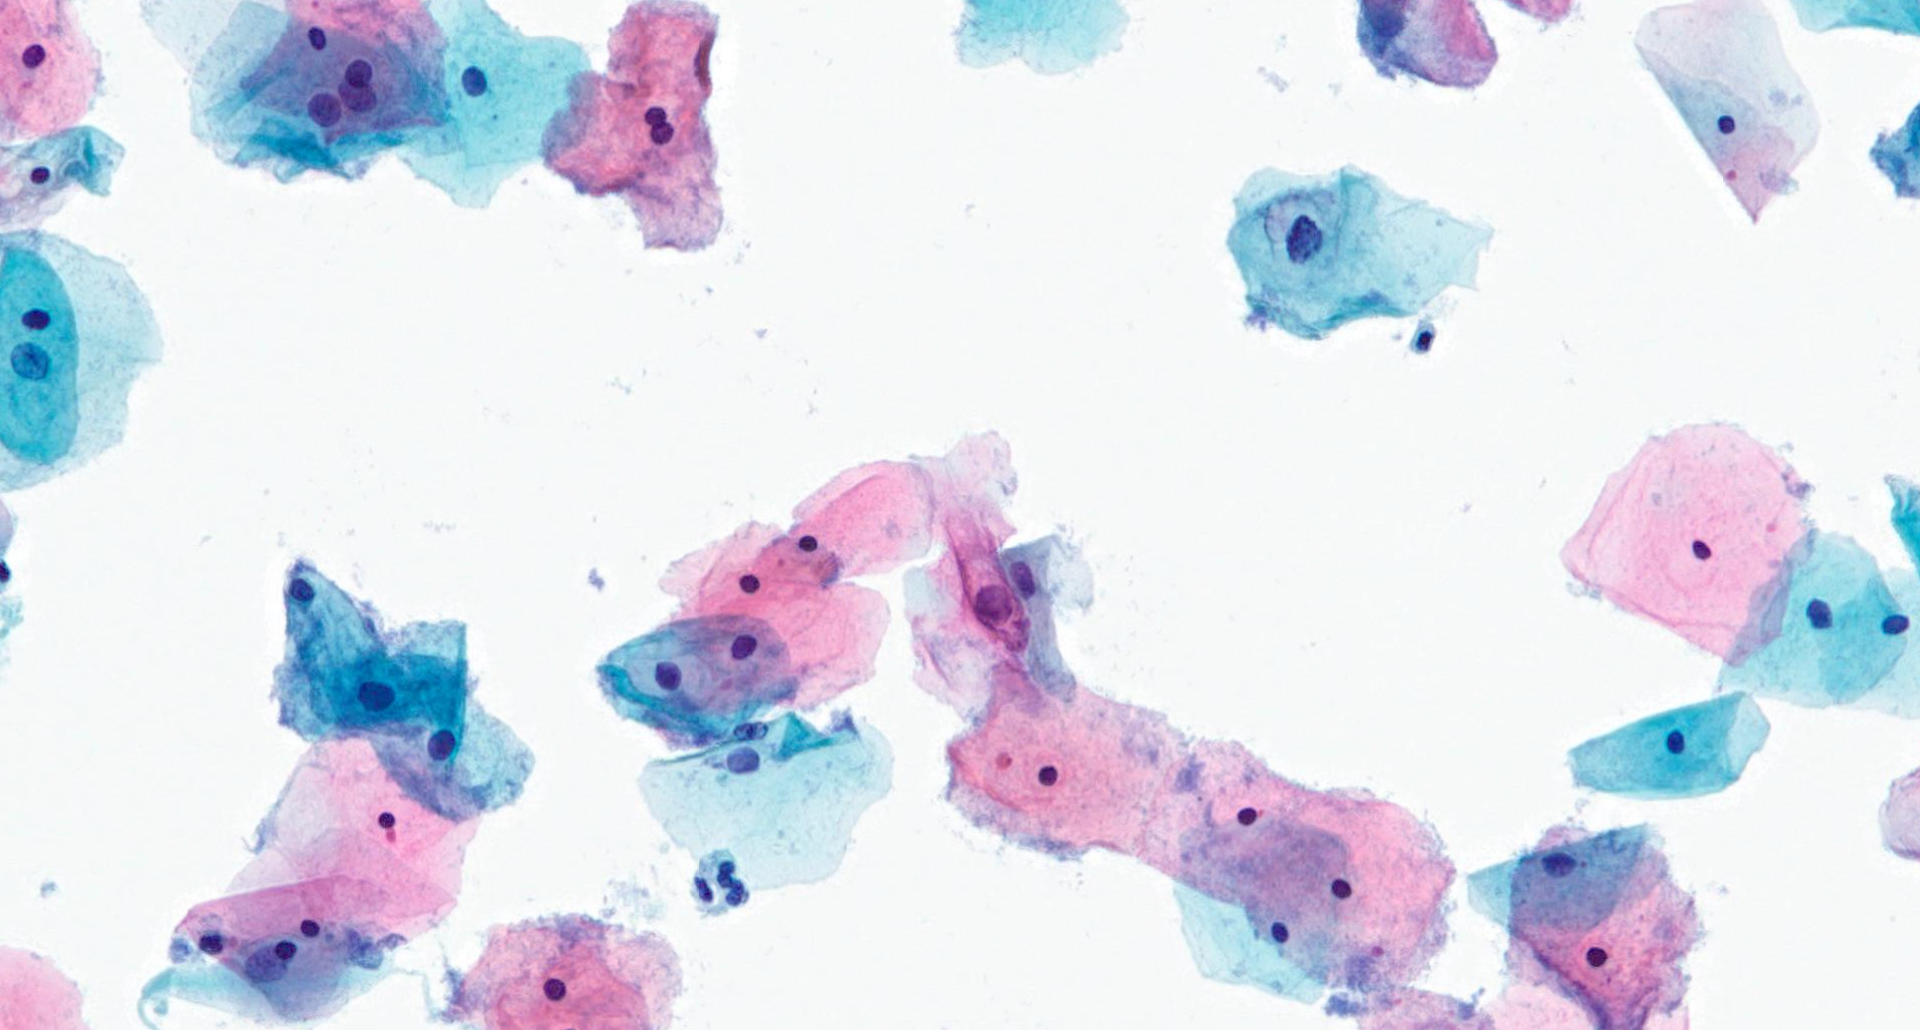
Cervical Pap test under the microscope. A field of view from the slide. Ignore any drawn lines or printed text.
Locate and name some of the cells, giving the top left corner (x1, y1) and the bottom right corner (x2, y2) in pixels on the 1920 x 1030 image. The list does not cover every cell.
- x1=230, y1=518, x2=544, y2=850: intermediate squamous cell(s)
- x1=363, y1=0, x2=758, y2=286: superficial squamous cell(s)
- x1=580, y1=602, x2=925, y2=936: intermediate squamous cell(s)
- x1=1191, y1=119, x2=1530, y2=401: ASC-US
- x1=1220, y1=762, x2=1480, y2=994: superficial squamous cell(s)
- x1=1532, y1=385, x2=1848, y2=674: superficial squamous cell(s)